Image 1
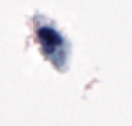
Cervical Pap test under the microscope.
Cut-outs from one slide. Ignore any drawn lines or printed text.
Finding: polymorphonuclear neutrophil(s)
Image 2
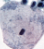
Finding: superficial squamous cell(s)
Category: normal cellular component
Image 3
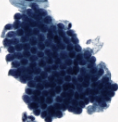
Finding: endocervical cell(s)
Category: normal cellular component
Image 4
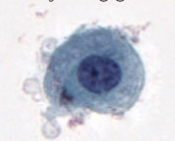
Finding: parabasal cell(s)
Category: normal cellular component
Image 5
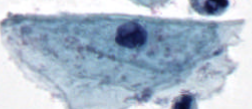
Finding: intermediate squamous cell(s)
Category: normal cellular component
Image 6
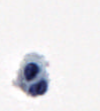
Finding: polymorphonuclear neutrophil(s)